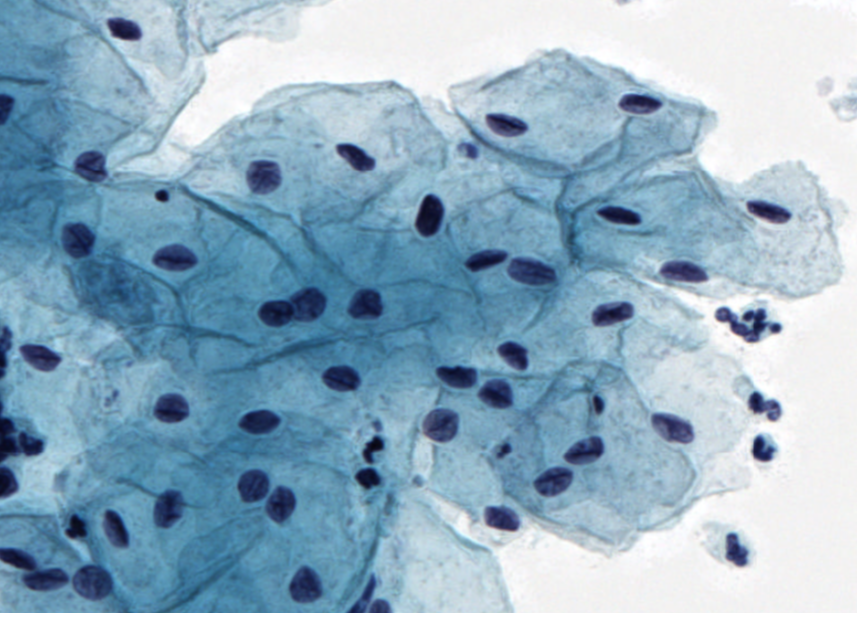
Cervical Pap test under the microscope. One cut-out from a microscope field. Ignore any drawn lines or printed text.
Intermediate squamous cell(s). Category: normal cellular component.